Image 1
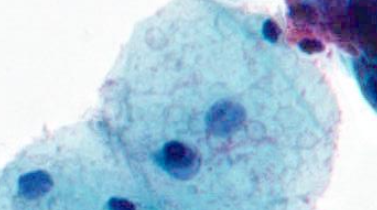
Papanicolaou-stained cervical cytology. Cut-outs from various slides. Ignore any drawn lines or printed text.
Seen here: intermediate squamous cell(s) (category: normal cellular component).
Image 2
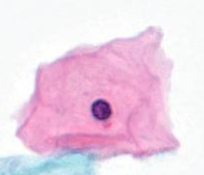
Superficial squamous cell(s).
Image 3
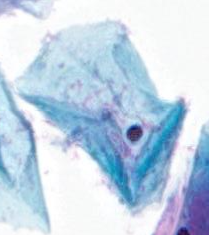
Read as superficial squamous cell(s).
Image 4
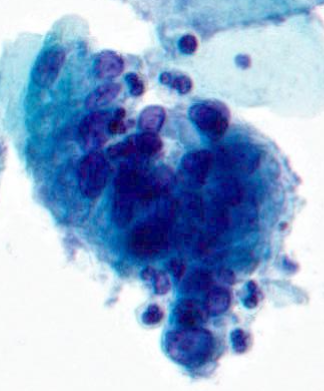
Endocervical glandular cell(s).